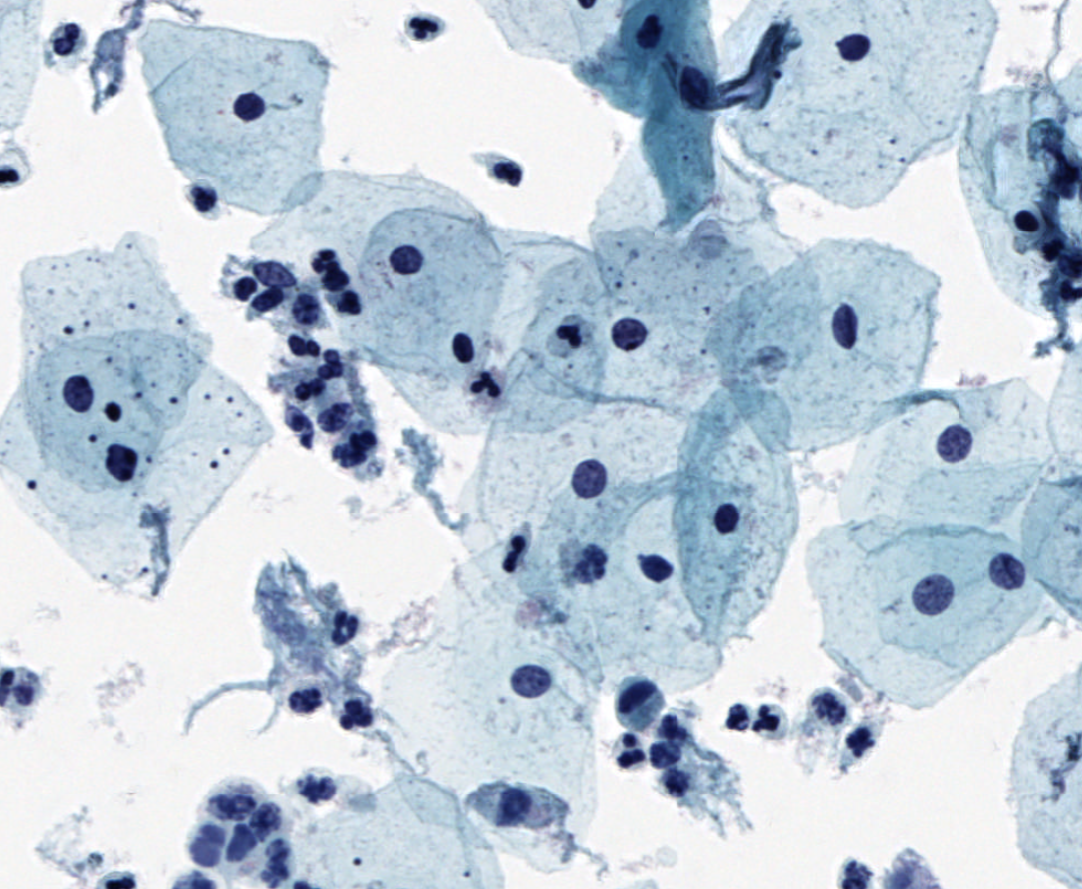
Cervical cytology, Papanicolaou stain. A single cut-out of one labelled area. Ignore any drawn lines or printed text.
Finding: intermediate squamous cell(s)
Category: normal cellular component